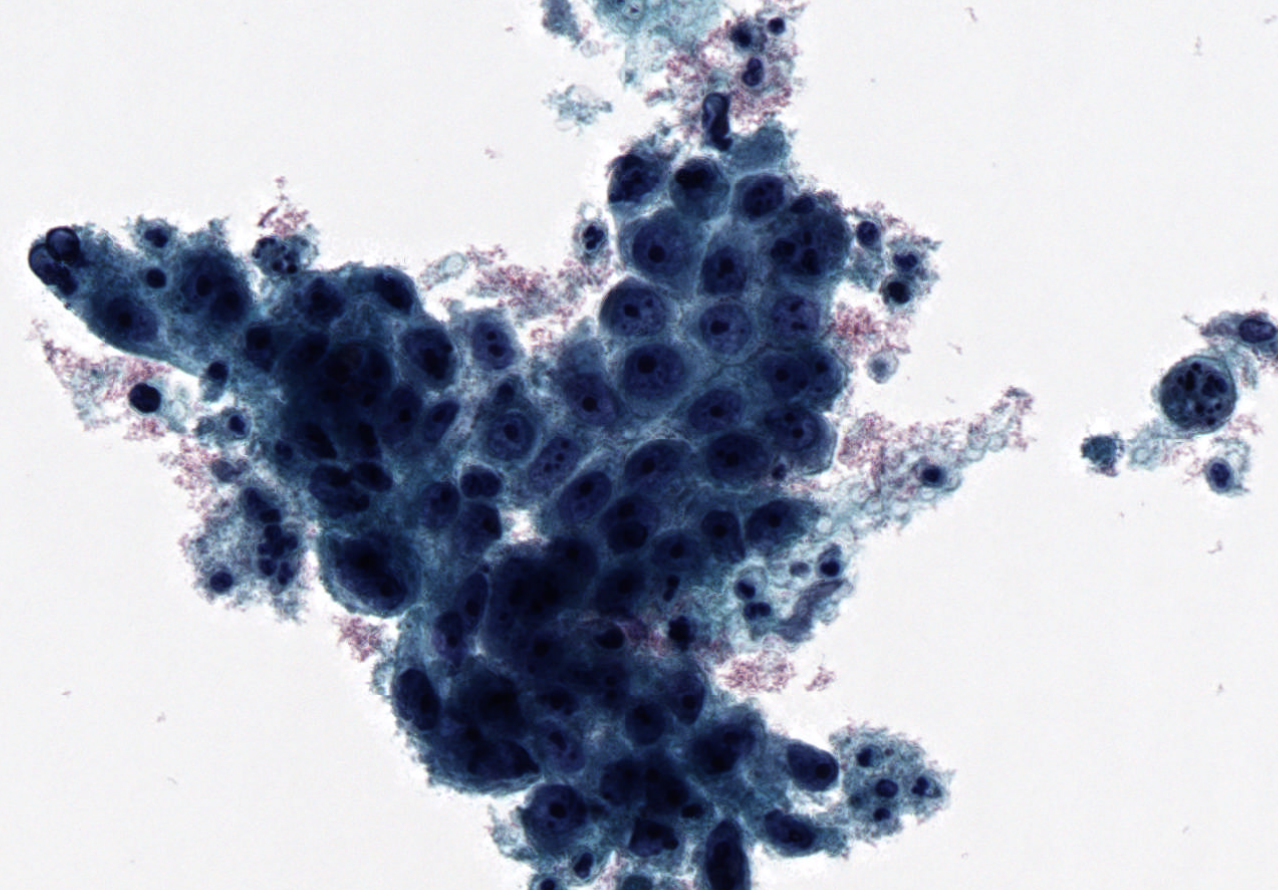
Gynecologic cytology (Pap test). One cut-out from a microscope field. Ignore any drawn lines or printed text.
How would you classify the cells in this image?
Interpretation: adenocarcinoma, not otherwise specified.